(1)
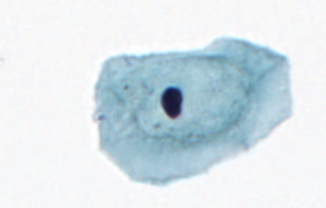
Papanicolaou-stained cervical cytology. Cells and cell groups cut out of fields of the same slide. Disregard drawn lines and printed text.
Finding: superficial squamous cell(s)
Category: normal cellular component
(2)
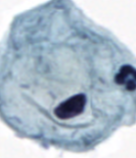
Finding: superficial squamous cell(s)
Category: normal cellular component
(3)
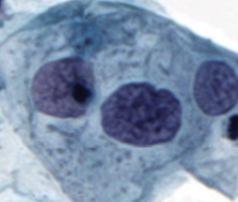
Finding: low-grade squamous intraepithelial lesion (LSIL)
Category: epithelial cell abnormality, squamous
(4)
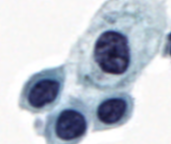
Finding: atypical squamous cells, cannot exclude HSIL (ASC-H)
Category: epithelial cell abnormality, squamous
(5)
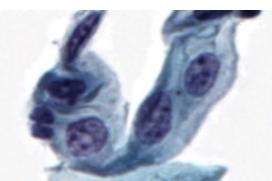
Finding: atypical squamous cells, cannot exclude HSIL (ASC-H)
Category: epithelial cell abnormality, squamous
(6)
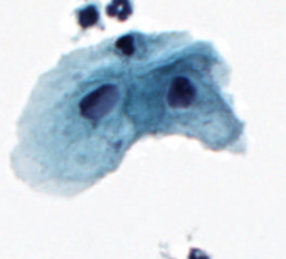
Finding: squamous metaplasia
Category: non-neoplastic finding